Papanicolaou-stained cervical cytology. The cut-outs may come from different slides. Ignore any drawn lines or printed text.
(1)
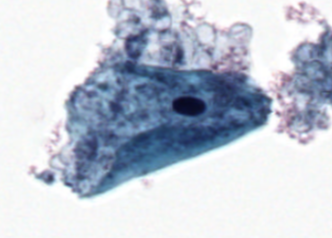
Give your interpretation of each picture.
The finding here is Gardnerella vaginalis (shift in flora suggestive of bacterial vaginosis).
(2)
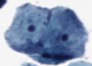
Read as Gardnerella vaginalis (shift in flora suggestive of bacterial vaginosis).
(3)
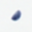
Seen here: Trichomonas vaginalis (category: organism).
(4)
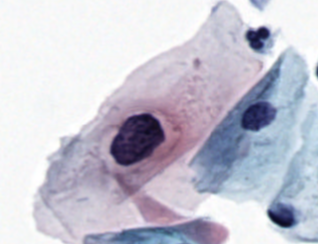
Interpretation: ASC-US.